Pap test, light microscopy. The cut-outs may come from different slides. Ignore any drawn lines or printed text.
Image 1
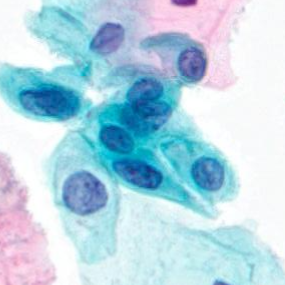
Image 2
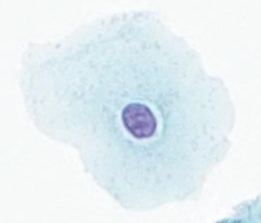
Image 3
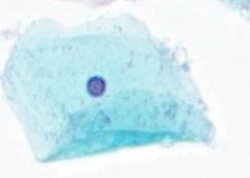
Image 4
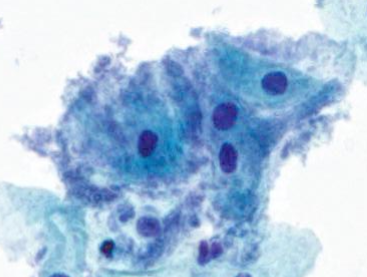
Image 1: atypical squamous cells, cannot exclude HSIL (ASC-H)
Image 2: intermediate squamous cell(s)
Image 3: superficial squamous cell(s)
Image 4: Gardnerella vaginalis